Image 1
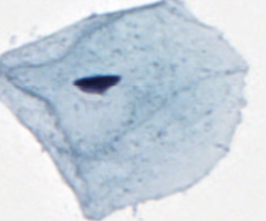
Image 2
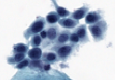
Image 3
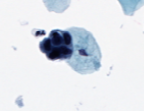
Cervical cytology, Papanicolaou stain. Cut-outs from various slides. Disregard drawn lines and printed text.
Image 1: superficial squamous cell(s)
Image 2: endocervical cell(s)
Image 3: high-grade squamous intraepithelial lesion (HSIL)